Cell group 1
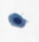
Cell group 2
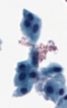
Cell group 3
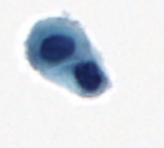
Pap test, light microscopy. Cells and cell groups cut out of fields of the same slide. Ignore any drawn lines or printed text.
{"cell_group_1": "squamous metaplasia", "cell_group_2": "squamous metaplasia", "cell_group_3": "squamous metaplasia"}